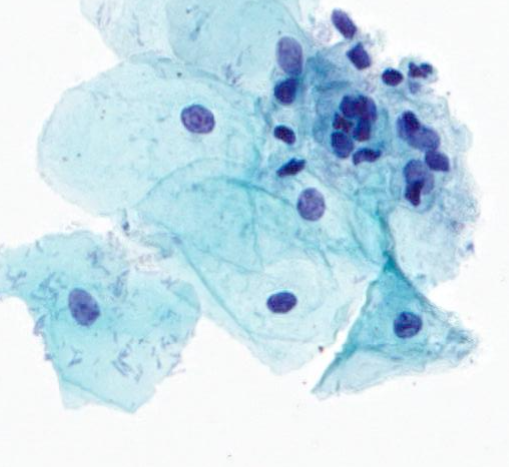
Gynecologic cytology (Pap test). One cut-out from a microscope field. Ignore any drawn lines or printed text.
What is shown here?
This shows intermediate squamous cell(s).